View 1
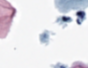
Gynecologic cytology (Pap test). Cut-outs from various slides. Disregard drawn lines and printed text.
Finding: Trichomonas vaginalis
Category: organism
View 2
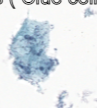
Finding: Gardnerella vaginalis
Category: organism
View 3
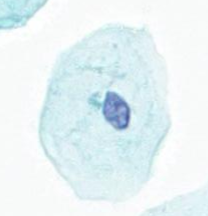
Finding: intermediate squamous cell(s)
Category: normal cellular component
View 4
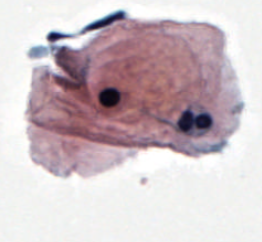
Finding: superficial squamous cell(s)
Category: normal cellular component
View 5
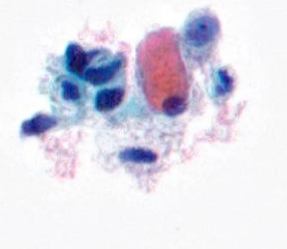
Finding: squamous cell carcinoma (SCC)
Category: epithelial cell abnormality, squamous
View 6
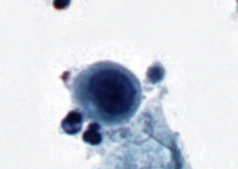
Finding: basal cell(s)
Category: normal cellular component
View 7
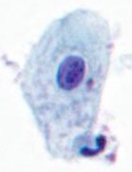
Finding: intermediate squamous cell(s)
Category: normal cellular component
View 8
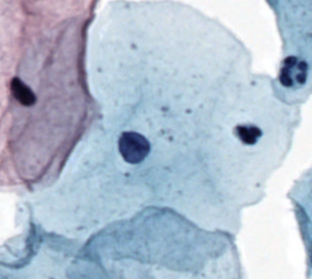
Finding: intermediate squamous cell(s)
Category: normal cellular component